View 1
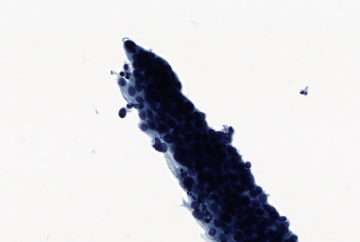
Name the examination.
Gynecologic cytology (Pap test).
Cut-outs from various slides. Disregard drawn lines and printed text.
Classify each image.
The finding here is ASC-H.
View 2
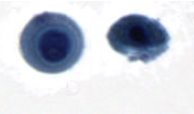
Read as parabasal cell(s).
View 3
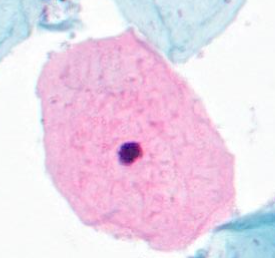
Interpretation: superficial squamous cell(s).
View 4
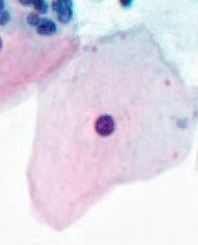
Interpretation: superficial squamous cell(s).
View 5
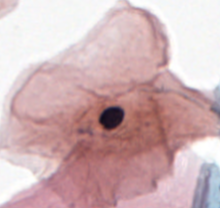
Superficial squamous cell(s). Category: normal cellular component.